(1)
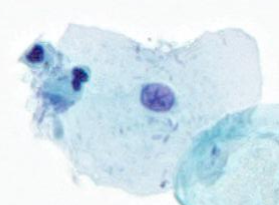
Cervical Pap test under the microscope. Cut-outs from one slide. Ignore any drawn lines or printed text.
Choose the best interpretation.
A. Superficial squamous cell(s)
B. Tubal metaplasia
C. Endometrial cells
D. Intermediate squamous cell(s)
D. Intermediate squamous cell(s)
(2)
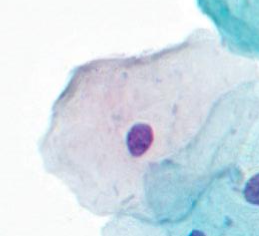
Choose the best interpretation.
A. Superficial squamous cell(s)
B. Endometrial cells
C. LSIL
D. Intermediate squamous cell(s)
D. Intermediate squamous cell(s)